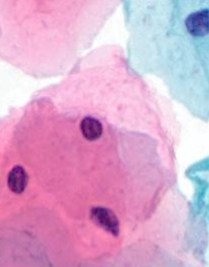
Pap test, light microscopy.
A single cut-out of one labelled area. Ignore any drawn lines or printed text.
Superficial squamous cell(s). Category: normal cellular component.